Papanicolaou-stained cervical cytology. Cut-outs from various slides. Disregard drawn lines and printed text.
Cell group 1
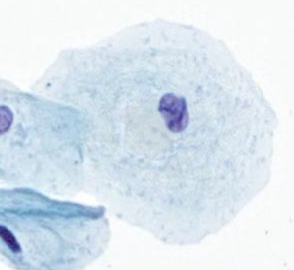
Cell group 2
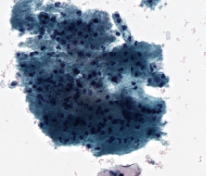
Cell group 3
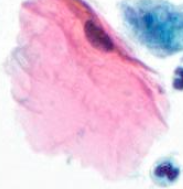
Cell group 1: intermediate squamous cell(s)
Cell group 2: atypical squamous cells, cannot exclude HSIL (ASC-H)
Cell group 3: superficial squamous cell(s)